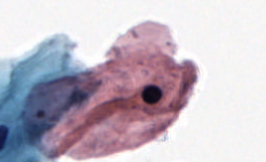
Gynecologic cytology (Pap test).
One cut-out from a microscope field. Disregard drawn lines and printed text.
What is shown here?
Superficial squamous cell(s).